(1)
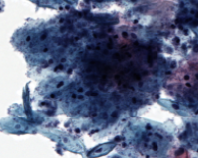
Gynecologic cytology (Pap test).
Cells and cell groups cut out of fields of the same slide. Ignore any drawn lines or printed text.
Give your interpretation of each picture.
Interpretation: Gardnerella vaginalis (shift in flora suggestive of bacterial vaginosis).
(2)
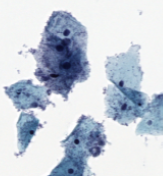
Gardnerella vaginalis (shift in flora suggestive of bacterial vaginosis).
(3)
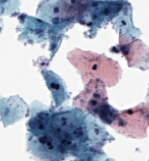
Seen here: Gardnerella vaginalis (shift in flora suggestive of bacterial vaginosis) (category: organism).